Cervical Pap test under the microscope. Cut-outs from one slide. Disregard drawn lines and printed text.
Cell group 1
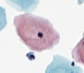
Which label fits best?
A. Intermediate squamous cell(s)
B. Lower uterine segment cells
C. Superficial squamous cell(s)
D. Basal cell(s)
C. Superficial squamous cell(s)
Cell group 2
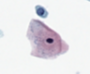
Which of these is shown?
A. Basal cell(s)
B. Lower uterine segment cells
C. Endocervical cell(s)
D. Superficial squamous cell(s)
D. Superficial squamous cell(s)
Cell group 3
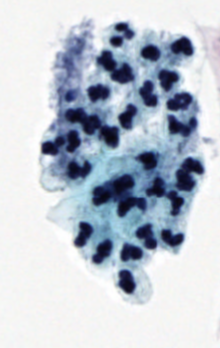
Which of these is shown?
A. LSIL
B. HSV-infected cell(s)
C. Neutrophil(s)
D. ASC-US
C. Neutrophil(s)